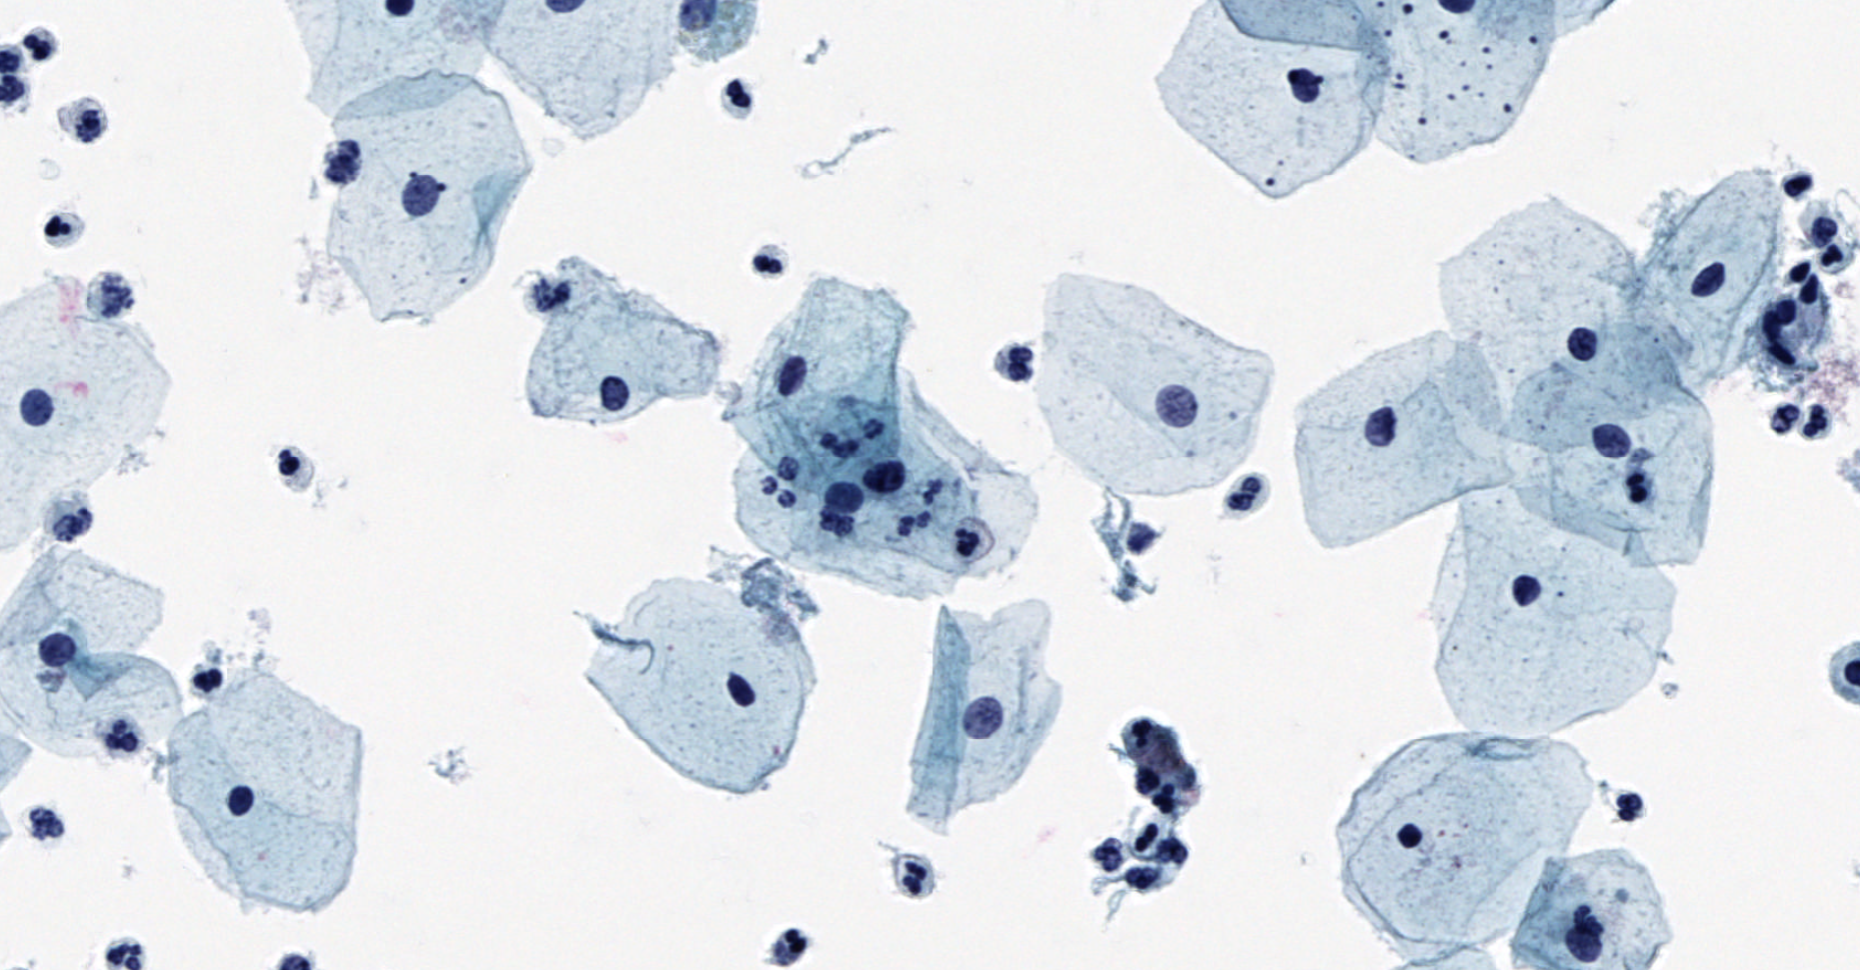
Papanicolaou-stained cervical cytology.
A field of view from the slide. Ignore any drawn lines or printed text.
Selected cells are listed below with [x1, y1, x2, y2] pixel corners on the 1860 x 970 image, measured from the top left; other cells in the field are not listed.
- [15, 390, 446, 970]: intermediate squamous cell(s)
- [245, 18, 568, 344]: intermediate squamous cell(s)
- [577, 265, 968, 751]: intermediate squamous cell(s)
- [704, 836, 975, 970]: neutrophil(s)
- [999, 252, 1307, 576]: intermediate squamous cell(s)
- [1108, 0, 1611, 195]: intermediate squamous cell(s)
- [1313, 180, 1860, 696]: intermediate squamous cell(s)
- [1320, 716, 1580, 965]: superficial squamous cell(s)